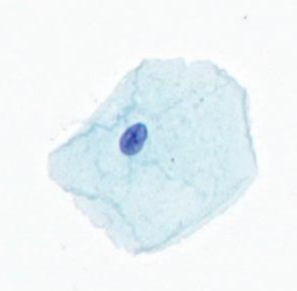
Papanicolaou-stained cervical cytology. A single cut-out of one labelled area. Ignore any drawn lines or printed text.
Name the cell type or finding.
The finding here is intermediate squamous cell(s).